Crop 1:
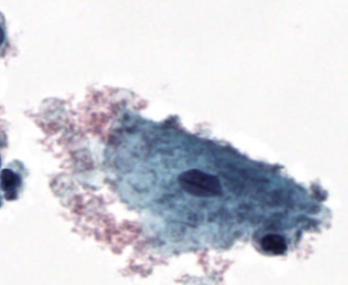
Pap test, light microscopy.
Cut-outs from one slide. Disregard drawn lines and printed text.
{"finding": "intermediate squamous cell(s)", "category": "normal cellular component"}
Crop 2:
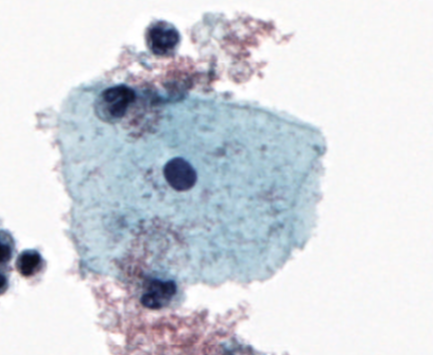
{"finding": "intermediate squamous cell(s)", "category": "normal cellular component"}